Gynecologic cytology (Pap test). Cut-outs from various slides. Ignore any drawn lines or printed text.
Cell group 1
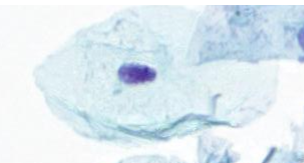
Seen here: ASC-US (category: epithelial cell abnormality, squamous).
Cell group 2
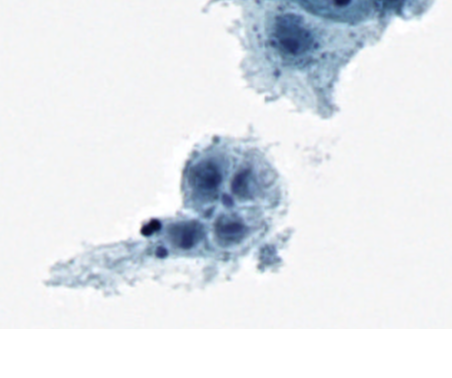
The finding here is Trichomonas vaginalis.
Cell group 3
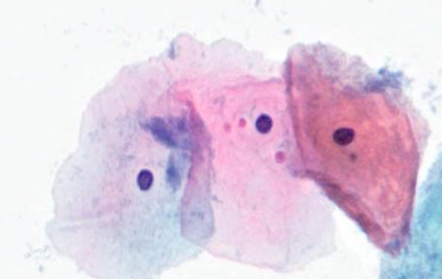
Superficial squamous cell(s). Category: normal cellular component.
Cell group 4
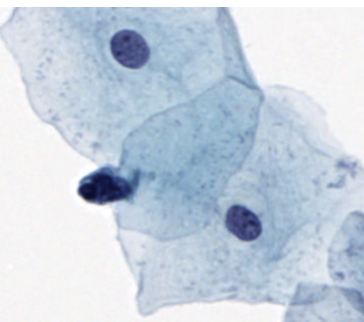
Seen here: intermediate squamous cell(s) (category: normal cellular component).
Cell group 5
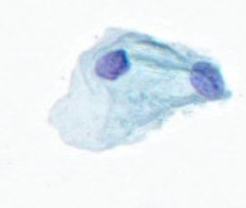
Intermediate squamous cell(s). Category: normal cellular component.